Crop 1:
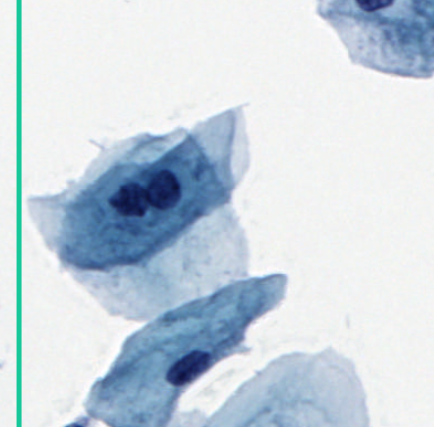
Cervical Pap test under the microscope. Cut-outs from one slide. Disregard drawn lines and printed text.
{"finding": "intermediate squamous cell(s)", "category": "normal cellular component"}
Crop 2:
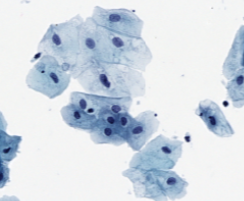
{"finding": "intermediate squamous cell(s)", "category": "normal cellular component"}
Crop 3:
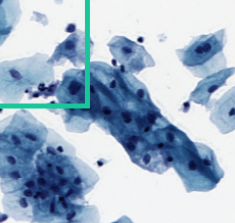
{"finding": "intermediate squamous cell(s)", "category": "normal cellular component"}
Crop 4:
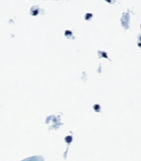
{"finding": "neutrophil(s)"}
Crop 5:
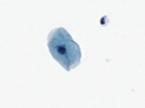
{"finding": "intermediate squamous cell(s)", "category": "normal cellular component"}